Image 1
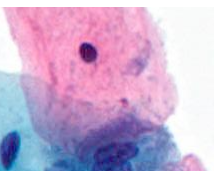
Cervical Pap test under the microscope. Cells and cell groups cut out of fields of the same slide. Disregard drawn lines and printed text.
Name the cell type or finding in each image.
The finding here is superficial squamous cell(s).
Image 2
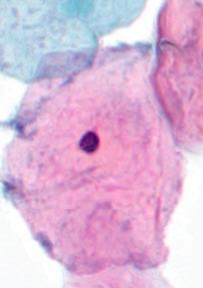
Interpretation: superficial squamous cell(s).
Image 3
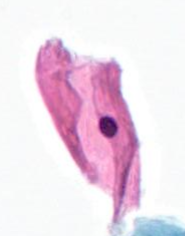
Seen here: superficial squamous cell(s) (category: normal cellular component).
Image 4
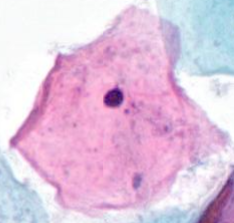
Superficial squamous cell(s). Category: normal cellular component.